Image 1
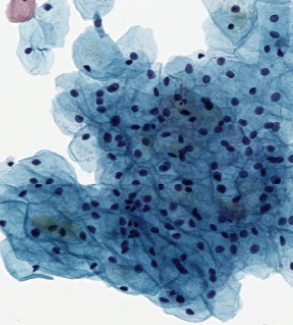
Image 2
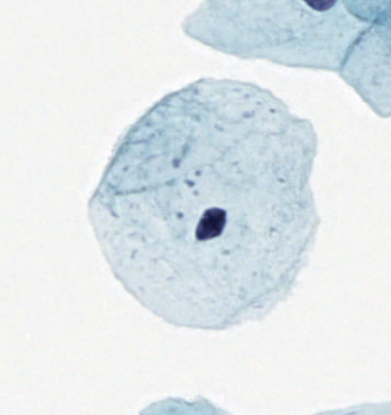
Papanicolaou-stained cervical cytology.
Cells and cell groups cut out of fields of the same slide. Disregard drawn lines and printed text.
{"image_1": "ASC-US", "image_2": "superficial squamous cell(s)"}